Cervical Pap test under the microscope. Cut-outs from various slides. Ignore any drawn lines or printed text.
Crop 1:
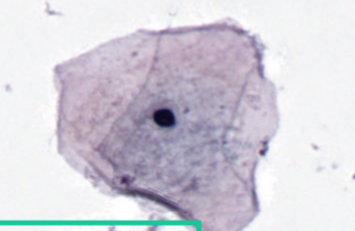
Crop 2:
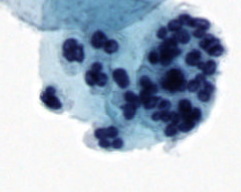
Crop 1: superficial squamous cell(s)
Crop 2: polymorphonuclear neutrophil(s)